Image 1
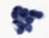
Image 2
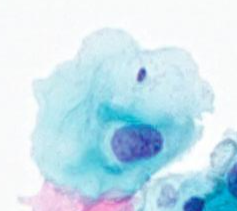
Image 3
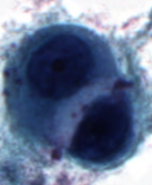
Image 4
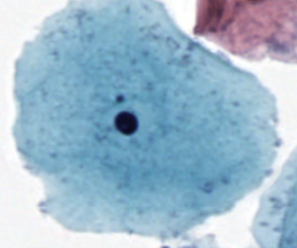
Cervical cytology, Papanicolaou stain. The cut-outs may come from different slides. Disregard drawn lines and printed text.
{"image_1": "HSIL", "image_2": "ASC-US", "image_3": "adenocarcinoma, NOS", "image_4": "superficial squamous cell(s)"}